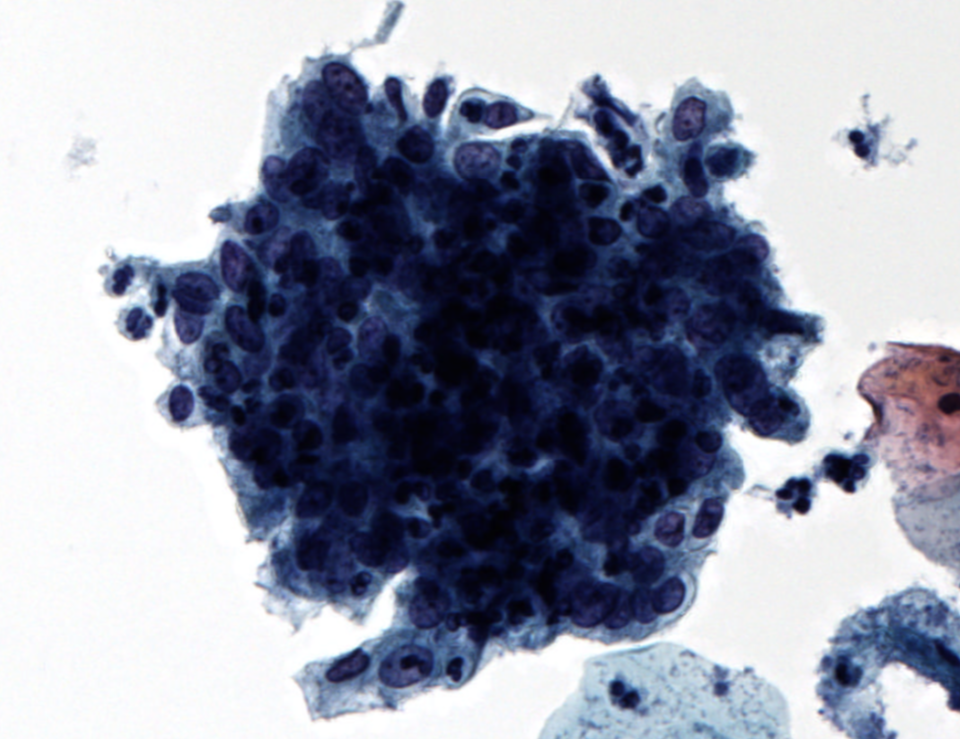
Gynecologic cytology (Pap test).
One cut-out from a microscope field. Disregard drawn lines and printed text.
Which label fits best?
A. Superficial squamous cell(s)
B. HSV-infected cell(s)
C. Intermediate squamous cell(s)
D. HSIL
D. HSIL